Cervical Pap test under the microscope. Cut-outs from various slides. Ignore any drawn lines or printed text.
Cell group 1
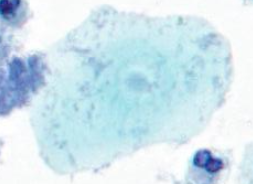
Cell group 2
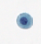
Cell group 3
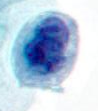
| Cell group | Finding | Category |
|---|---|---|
| 1 | Gardnerella vaginalis (shift in flora suggestive of bacterial vaginosis) | organism |
| 2 | basal cell(s) | normal cellular component |
| 3 | ASC-H | epithelial cell abnormality, squamous |